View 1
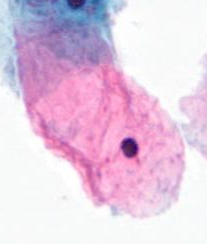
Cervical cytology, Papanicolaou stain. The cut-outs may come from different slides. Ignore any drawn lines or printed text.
{"finding": "superficial squamous cell(s)", "category": "normal cellular component"}
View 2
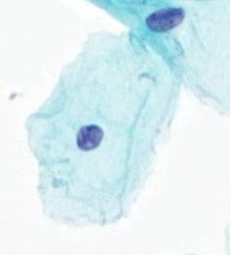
{"finding": "intermediate squamous cell(s)", "category": "normal cellular component"}
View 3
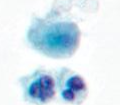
{"finding": "Trichomonas vaginalis", "category": "organism"}
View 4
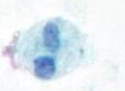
{"finding": "squamous metaplasia", "category": "non-neoplastic finding"}
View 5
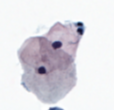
{"finding": "superficial squamous cell(s)", "category": "normal cellular component"}